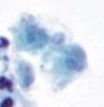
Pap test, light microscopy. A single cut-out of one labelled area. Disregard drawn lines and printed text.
Finding: Trichomonas vaginalis
Category: organism